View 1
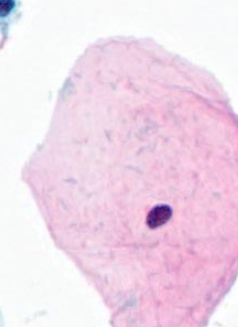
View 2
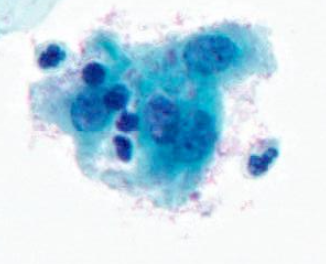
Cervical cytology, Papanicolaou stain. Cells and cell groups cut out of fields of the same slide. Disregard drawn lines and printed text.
View 1: superficial squamous cell(s)
View 2: squamous metaplasia